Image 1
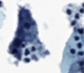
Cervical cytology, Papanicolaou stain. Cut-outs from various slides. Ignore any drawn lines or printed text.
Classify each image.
Seen here: shift in flora suggestive of bacterial vaginosis (category: organism).
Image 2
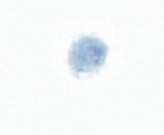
Seen here: Trichomonas vaginalis (category: organism).
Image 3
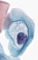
Low-grade squamous intraepithelial lesion (LSIL).
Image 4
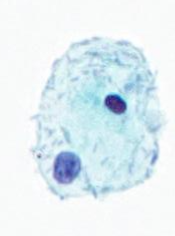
The finding here is superficial squamous cell(s).